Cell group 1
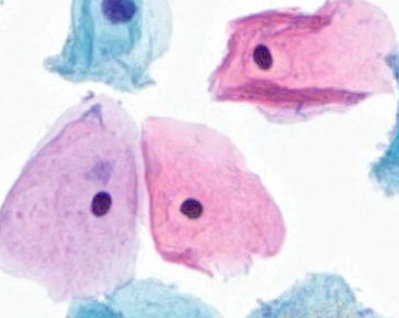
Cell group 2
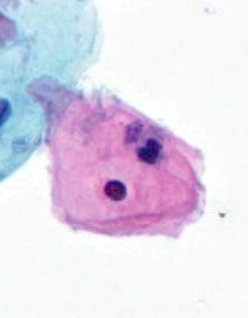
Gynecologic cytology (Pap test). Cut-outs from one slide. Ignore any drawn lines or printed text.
Cell group 1: superficial squamous cell(s)
Cell group 2: superficial squamous cell(s)